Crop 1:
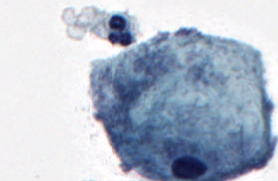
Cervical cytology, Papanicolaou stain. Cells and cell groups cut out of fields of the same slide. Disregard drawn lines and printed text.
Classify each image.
Seen here: intermediate squamous cell(s) (category: normal cellular component).
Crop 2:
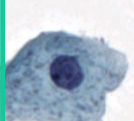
Intermediate squamous cell(s).
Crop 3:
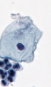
This shows intermediate squamous cell(s).